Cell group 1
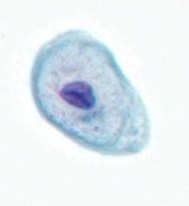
Gynecologic cytology (Pap test).
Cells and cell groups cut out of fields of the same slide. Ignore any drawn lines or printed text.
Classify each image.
Interpretation: intermediate squamous cell(s).
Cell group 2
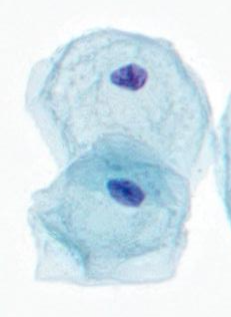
Intermediate squamous cell(s). Category: normal cellular component.
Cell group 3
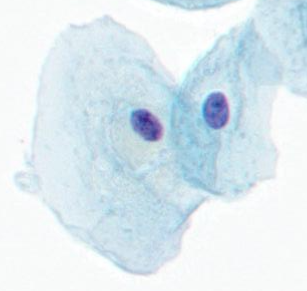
Seen here: intermediate squamous cell(s) (category: normal cellular component).
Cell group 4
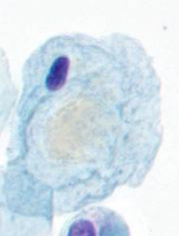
Superficial squamous cell(s). Category: normal cellular component.
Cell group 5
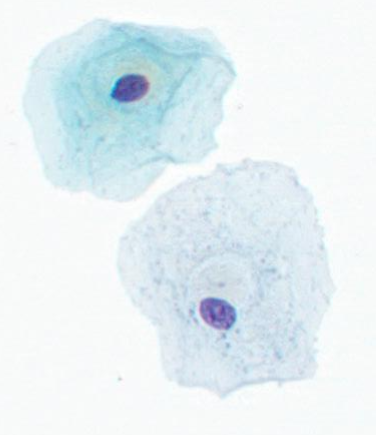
Read as intermediate squamous cell(s).
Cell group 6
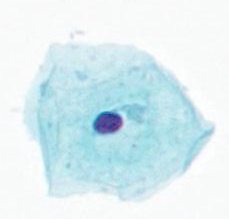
This shows intermediate squamous cell(s).
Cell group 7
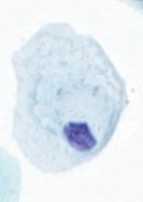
Intermediate squamous cell(s). Category: normal cellular component.
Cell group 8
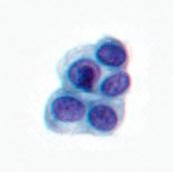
Seen here: atypical squamous cells, cannot exclude HSIL (ASC-H) (category: epithelial cell abnormality, squamous).